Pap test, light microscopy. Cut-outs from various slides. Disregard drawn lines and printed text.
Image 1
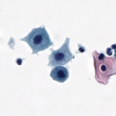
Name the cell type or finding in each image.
Read as squamous metaplasia.
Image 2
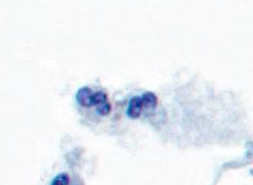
This shows neutrophil(s).
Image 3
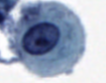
Interpretation: parabasal cell(s).